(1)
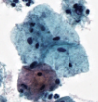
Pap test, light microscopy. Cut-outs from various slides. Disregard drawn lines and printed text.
Finding: superficial squamous cell(s)
Category: normal cellular component
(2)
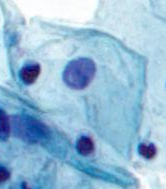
Finding: intermediate squamous cell(s)
Category: normal cellular component
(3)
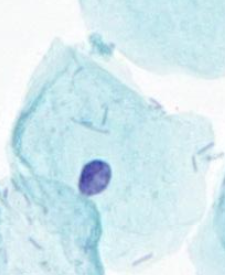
Finding: superficial squamous cell(s)
Category: normal cellular component
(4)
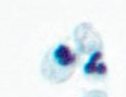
Finding: polymorphonuclear neutrophil(s)
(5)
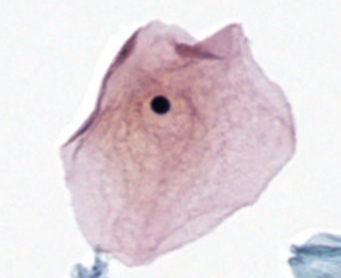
Finding: superficial squamous cell(s)
Category: normal cellular component
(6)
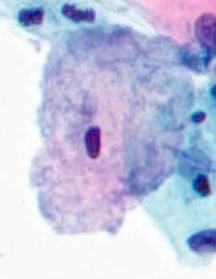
Finding: Gardnerella vaginalis (shift in flora suggestive of bacterial vaginosis)
Category: organism
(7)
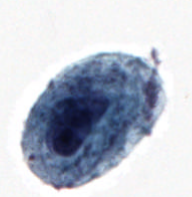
Finding: LSIL
Category: epithelial cell abnormality, squamous
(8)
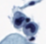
Finding: high-grade squamous intraepithelial lesion (HSIL)
Category: epithelial cell abnormality, squamous